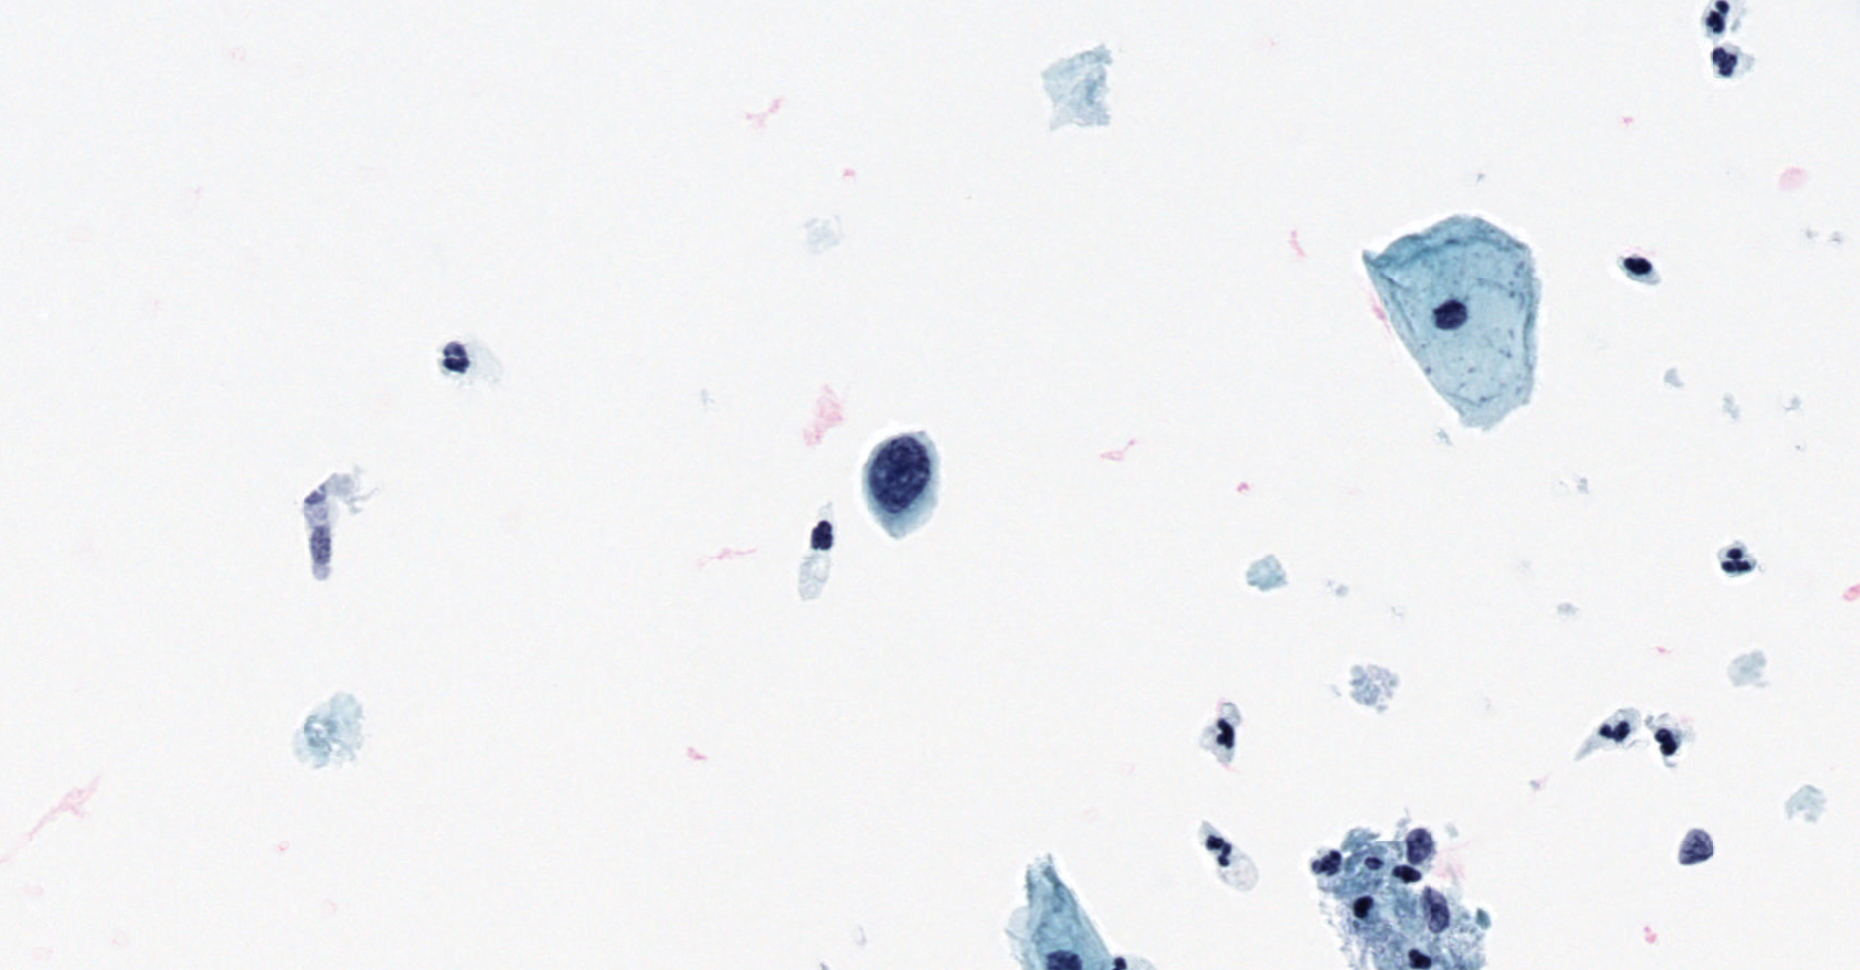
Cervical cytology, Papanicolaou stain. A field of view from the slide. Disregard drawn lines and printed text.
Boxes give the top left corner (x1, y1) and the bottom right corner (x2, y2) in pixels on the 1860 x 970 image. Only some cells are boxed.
1. ASC-H: x1=809, y1=368, x2=968, y2=576
2. Intermediate squamous cell(s): x1=1285, y1=167, x2=1602, y2=501